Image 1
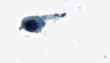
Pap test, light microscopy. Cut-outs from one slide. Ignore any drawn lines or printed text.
Finding: high-grade squamous intraepithelial lesion (HSIL)
Category: epithelial cell abnormality, squamous
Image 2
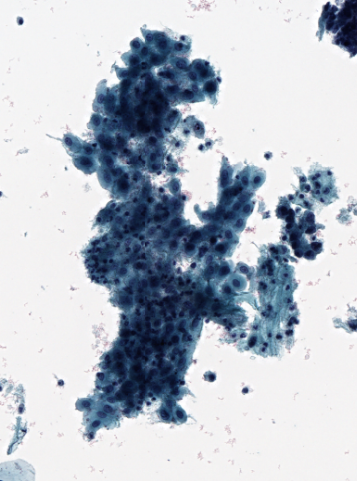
Finding: high-grade squamous intraepithelial lesion (HSIL)
Category: epithelial cell abnormality, squamous